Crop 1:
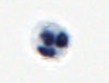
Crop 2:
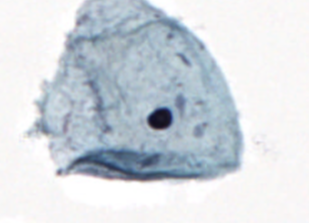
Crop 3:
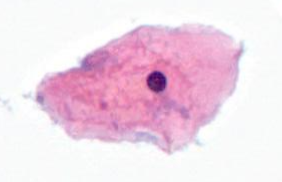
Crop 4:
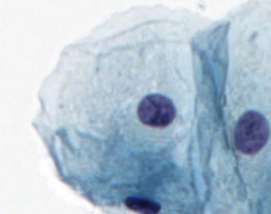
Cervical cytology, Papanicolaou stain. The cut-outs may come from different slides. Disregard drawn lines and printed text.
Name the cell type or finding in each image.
Crop 1: neutrophil(s)
Crop 2: superficial squamous cell(s)
Crop 3: superficial squamous cell(s)
Crop 4: intermediate squamous cell(s)